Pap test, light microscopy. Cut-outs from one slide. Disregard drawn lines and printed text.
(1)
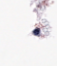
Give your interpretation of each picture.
The finding here is neutrophil(s).
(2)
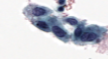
Interpretation: high-grade squamous intraepithelial lesion (HSIL).
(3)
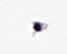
The finding here is lymphocyte(s).
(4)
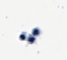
Interpretation: neutrophil(s).
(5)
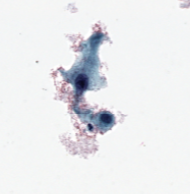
Atypical squamous cells of undetermined significance (ASC-US).
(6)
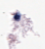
Read as lymphocyte(s).